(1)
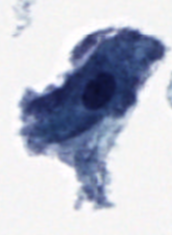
Papanicolaou-stained cervical cytology.
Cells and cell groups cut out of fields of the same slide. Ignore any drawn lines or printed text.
The finding here is Gardnerella vaginalis (shift in flora suggestive of bacterial vaginosis).
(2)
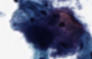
Gardnerella vaginalis (shift in flora suggestive of bacterial vaginosis). Category: organism.
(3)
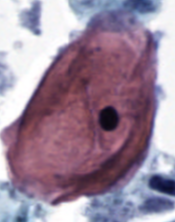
The finding here is superficial squamous cell(s).
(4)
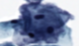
Read as Gardnerella vaginalis (shift in flora suggestive of bacterial vaginosis).
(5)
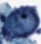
Gardnerella vaginalis (shift in flora suggestive of bacterial vaginosis).